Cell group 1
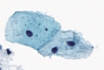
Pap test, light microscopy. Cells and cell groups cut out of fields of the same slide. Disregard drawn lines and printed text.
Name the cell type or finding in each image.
Interpretation: superficial squamous cell(s).
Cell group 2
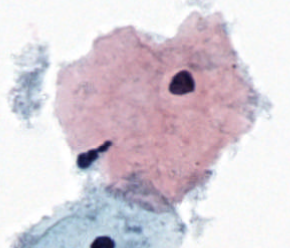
The finding here is superficial squamous cell(s).
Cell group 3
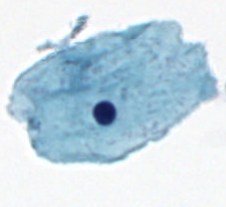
This shows superficial squamous cell(s).
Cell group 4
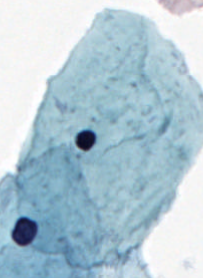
Superficial squamous cell(s). Category: normal cellular component.
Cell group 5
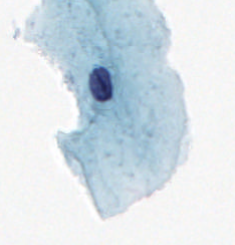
Interpretation: intermediate squamous cell(s).